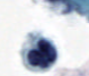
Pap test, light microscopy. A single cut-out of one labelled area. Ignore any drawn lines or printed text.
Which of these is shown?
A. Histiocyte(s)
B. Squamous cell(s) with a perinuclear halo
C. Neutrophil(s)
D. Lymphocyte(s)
C. Neutrophil(s)